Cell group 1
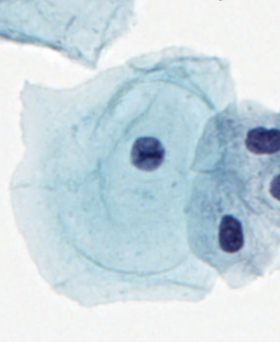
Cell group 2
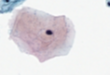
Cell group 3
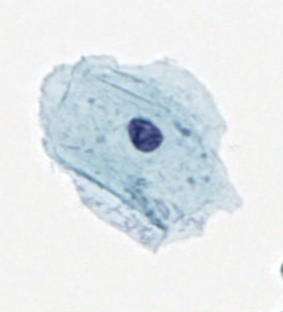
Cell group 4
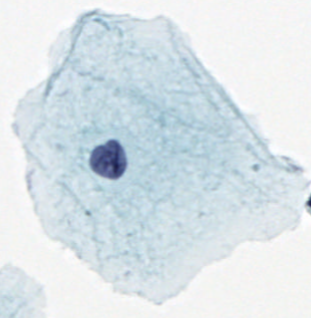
Cervical Pap test under the microscope.
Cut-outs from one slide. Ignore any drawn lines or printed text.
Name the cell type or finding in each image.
Cell group 1: intermediate squamous cell(s)
Cell group 2: superficial squamous cell(s)
Cell group 3: intermediate squamous cell(s)
Cell group 4: intermediate squamous cell(s)